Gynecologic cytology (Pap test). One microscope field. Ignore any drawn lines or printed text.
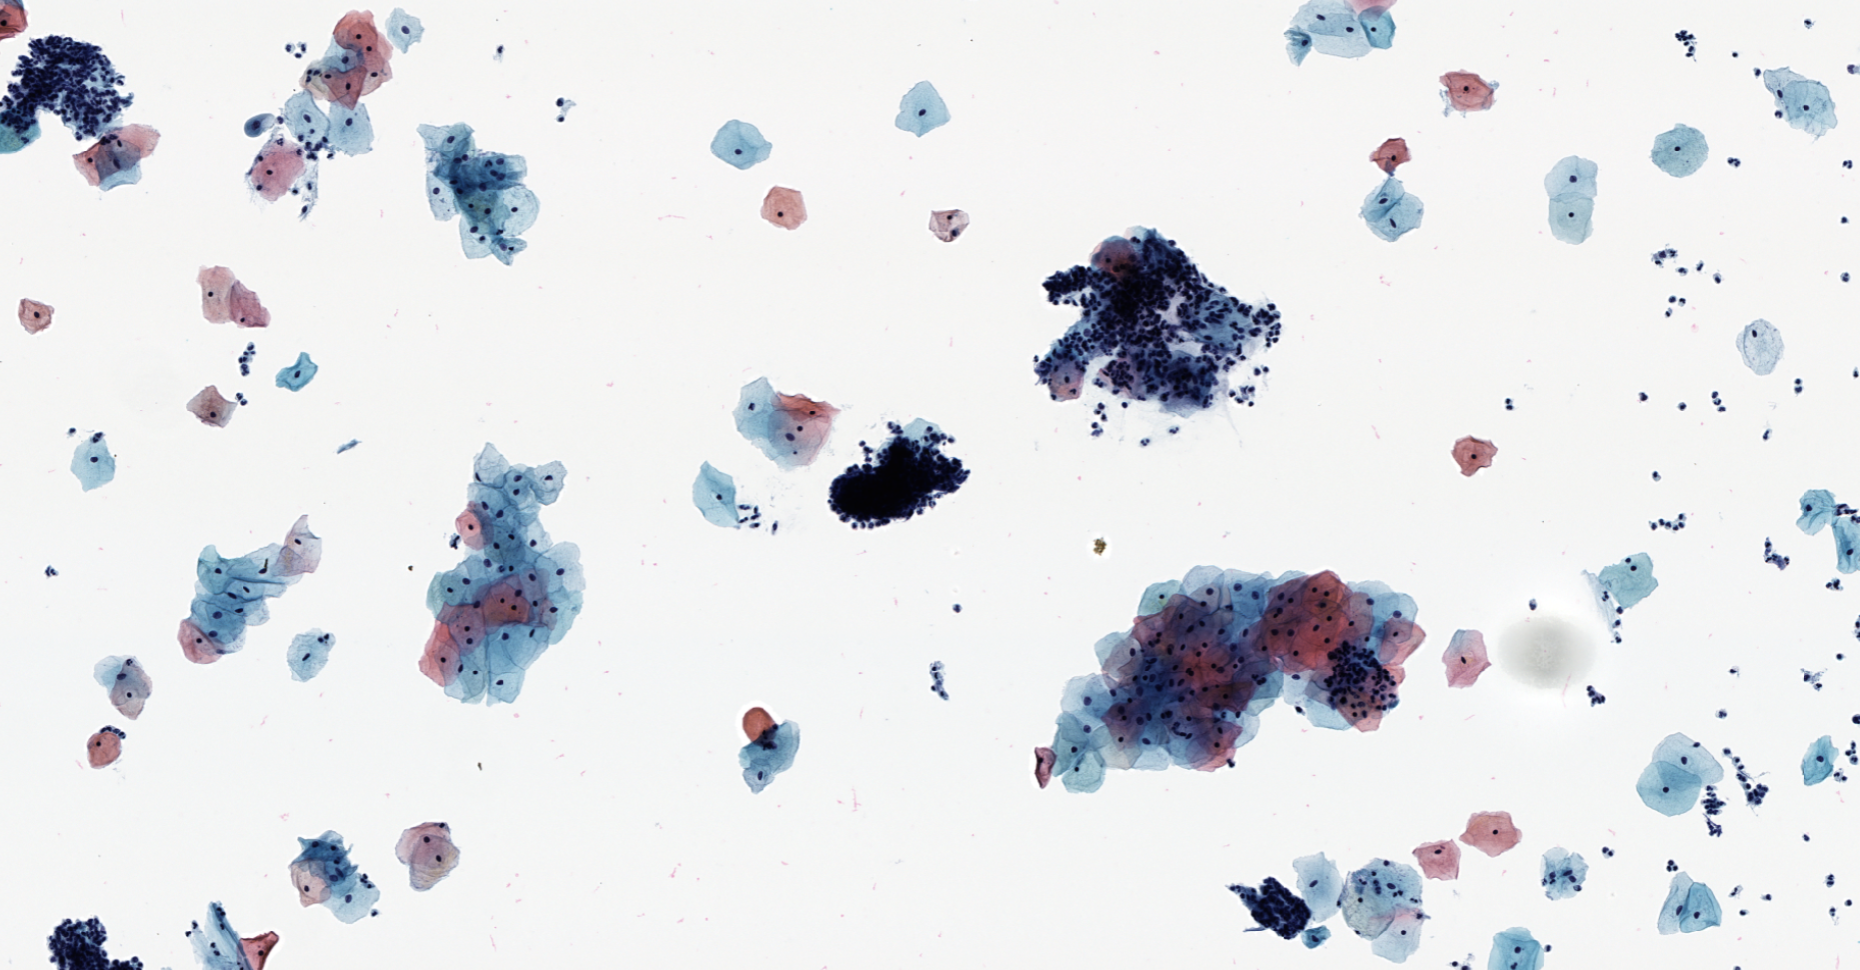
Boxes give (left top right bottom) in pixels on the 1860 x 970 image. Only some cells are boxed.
Neutrophil(s) at (791 403 1003 567)